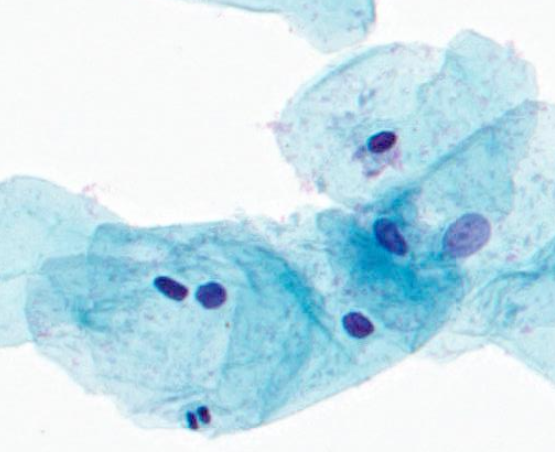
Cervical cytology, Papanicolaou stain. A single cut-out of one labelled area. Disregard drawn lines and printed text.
The finding here is superficial squamous cell(s).